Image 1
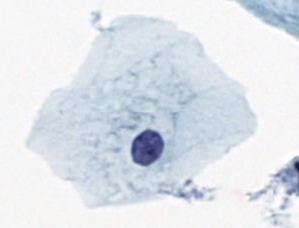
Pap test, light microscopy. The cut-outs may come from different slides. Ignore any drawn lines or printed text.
Interpretation: intermediate squamous cell(s).
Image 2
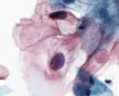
Read as low-grade squamous intraepithelial lesion (LSIL).
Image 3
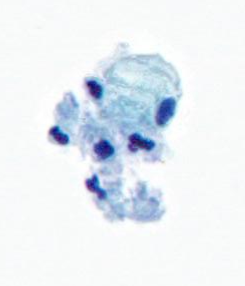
This shows neutrophil(s).
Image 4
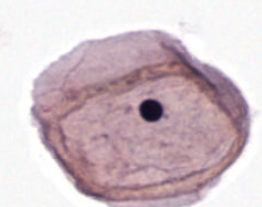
The finding here is superficial squamous cell(s).